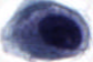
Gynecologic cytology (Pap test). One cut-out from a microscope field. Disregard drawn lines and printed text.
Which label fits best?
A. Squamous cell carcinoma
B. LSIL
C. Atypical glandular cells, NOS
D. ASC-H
D. ASC-H